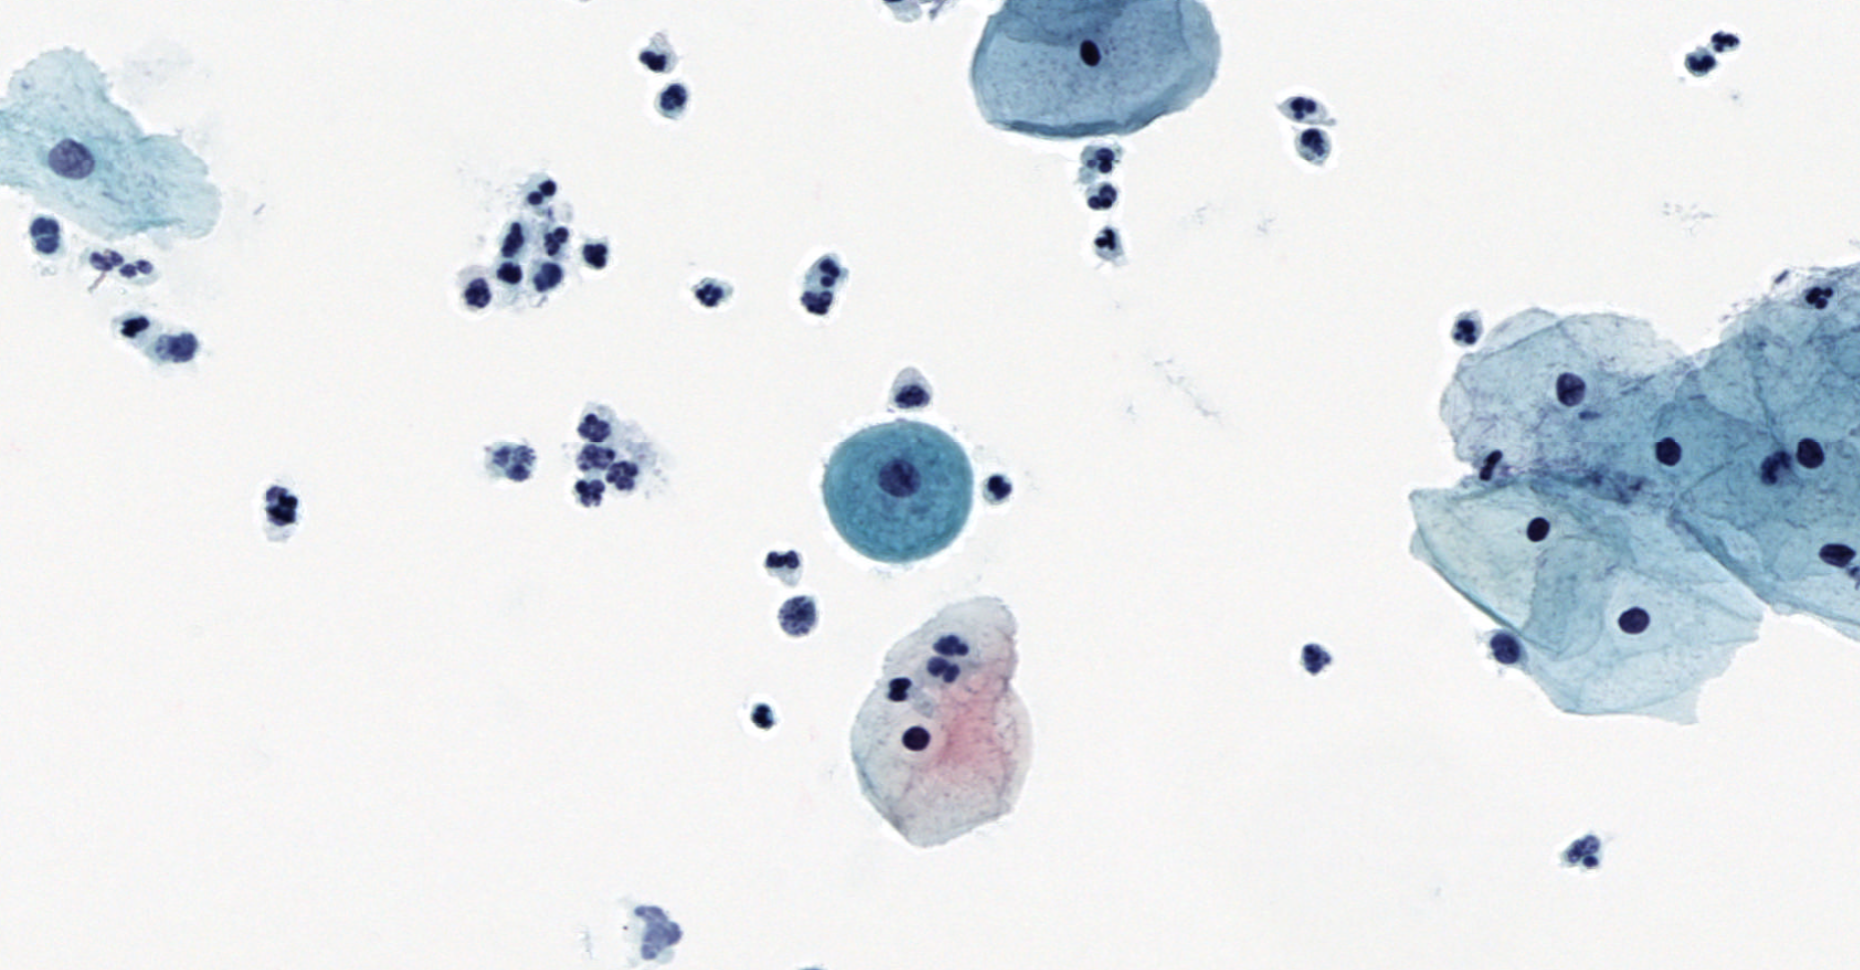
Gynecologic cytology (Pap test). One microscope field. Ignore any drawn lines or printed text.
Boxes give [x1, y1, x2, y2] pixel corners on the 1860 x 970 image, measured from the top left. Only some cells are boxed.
Intermediate squamous cell(s) at [26, 25, 393, 287]
Lymphocyte(s) at [444, 257, 517, 327]
Basal cell(s) at [795, 412, 1018, 567]
Superficial squamous cell(s) at [822, 567, 1080, 858]
Lymphocyte(s) at [860, 347, 958, 415]
Intermediate squamous cell(s) at [1386, 281, 1768, 519]
Intermediate squamous cell(s) at [1493, 523, 1818, 796]